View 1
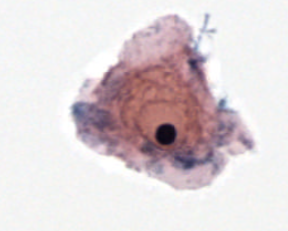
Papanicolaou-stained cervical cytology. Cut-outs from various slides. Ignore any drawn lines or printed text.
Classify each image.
Interpretation: superficial squamous cell(s).
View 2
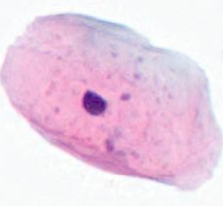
Read as superficial squamous cell(s).